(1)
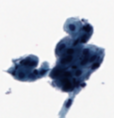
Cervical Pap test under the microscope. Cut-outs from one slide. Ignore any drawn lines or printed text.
Squamous metaplasia.
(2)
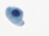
Squamous metaplasia. Category: non-neoplastic finding.
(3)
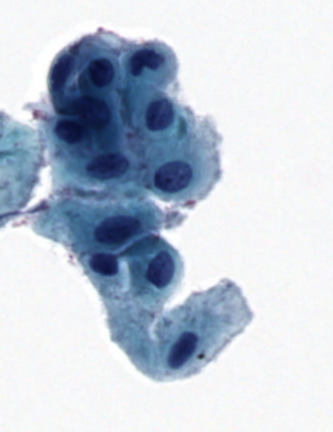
Seen here: squamous metaplasia (category: non-neoplastic finding).
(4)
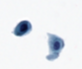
Squamous metaplasia.
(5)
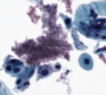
Interpretation: squamous metaplasia.
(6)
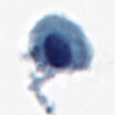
This shows squamous metaplasia.